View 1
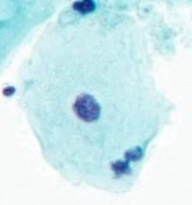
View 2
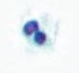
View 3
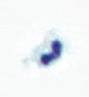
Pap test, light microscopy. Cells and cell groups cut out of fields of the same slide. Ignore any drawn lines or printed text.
View 1: intermediate squamous cell(s)
View 2: neutrophil(s)
View 3: neutrophil(s)